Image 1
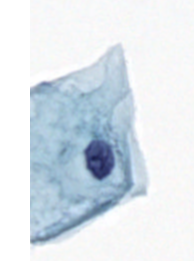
Cervical cytology, Papanicolaou stain.
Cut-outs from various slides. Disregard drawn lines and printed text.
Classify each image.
The finding here is intermediate squamous cell(s).
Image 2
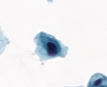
Seen here: atypical squamous cells of undetermined significance (ASC-US) (category: epithelial cell abnormality, squamous).
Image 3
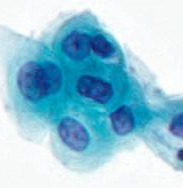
Squamous metaplasia. Category: non-neoplastic finding.
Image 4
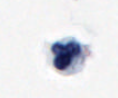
This shows neutrophil(s).
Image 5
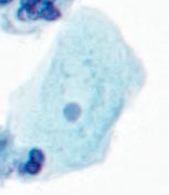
This shows superficial squamous cell(s).